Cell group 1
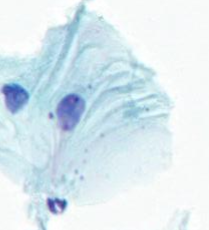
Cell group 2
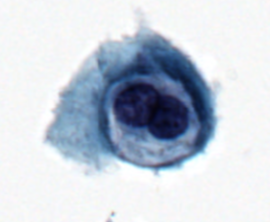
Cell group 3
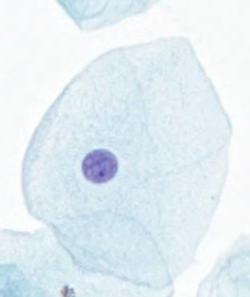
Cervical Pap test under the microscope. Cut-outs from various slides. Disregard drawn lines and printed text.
Cell group 1: intermediate squamous cell(s)
Cell group 2: LSIL
Cell group 3: intermediate squamous cell(s)